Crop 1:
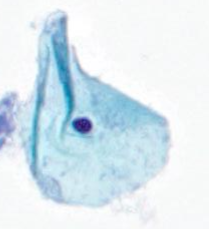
Cervical Pap test under the microscope.
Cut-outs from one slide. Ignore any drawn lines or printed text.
Finding: superficial squamous cell(s)
Category: normal cellular component
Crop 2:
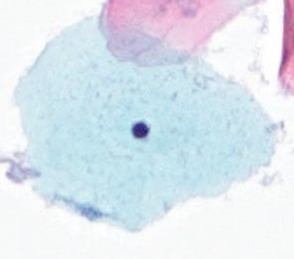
Finding: superficial squamous cell(s)
Category: normal cellular component
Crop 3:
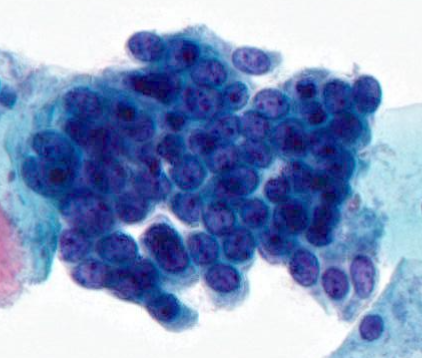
Finding: endocervical glandular cell(s)
Category: normal cellular component
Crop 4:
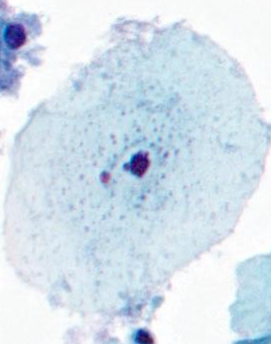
Finding: superficial squamous cell(s)
Category: normal cellular component
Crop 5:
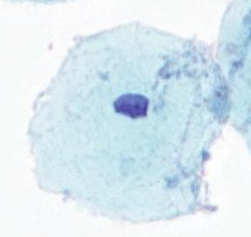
Finding: intermediate squamous cell(s)
Category: normal cellular component
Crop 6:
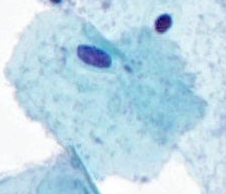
Finding: intermediate squamous cell(s)
Category: normal cellular component